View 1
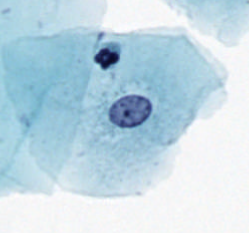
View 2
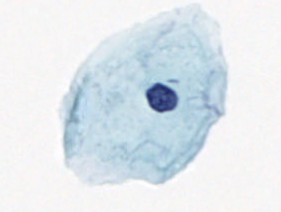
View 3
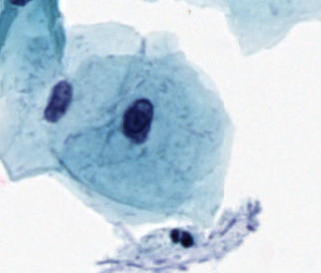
Pap test, light microscopy.
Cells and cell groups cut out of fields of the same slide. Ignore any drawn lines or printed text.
View 1: intermediate squamous cell(s)
View 2: intermediate squamous cell(s)
View 3: superficial squamous cell(s)